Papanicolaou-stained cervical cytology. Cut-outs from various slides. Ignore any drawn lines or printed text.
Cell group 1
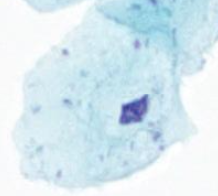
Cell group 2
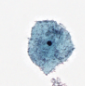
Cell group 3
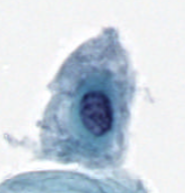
Cell group 1: superficial squamous cell(s)
Cell group 2: Gardnerella vaginalis
Cell group 3: squamous metaplasia